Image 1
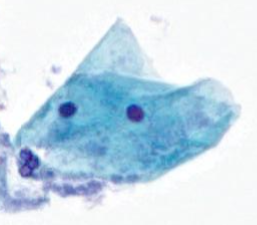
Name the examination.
Papanicolaou-stained cervical cytology.
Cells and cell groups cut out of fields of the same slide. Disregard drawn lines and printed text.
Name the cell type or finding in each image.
Interpretation: shift in flora suggestive of bacterial vaginosis.
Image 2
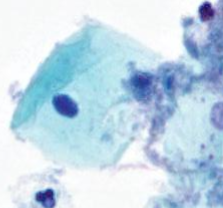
Interpretation: intermediate squamous cell(s).
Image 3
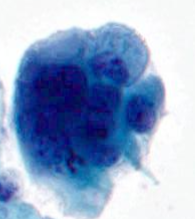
The finding here is endocervical glandular cell(s).